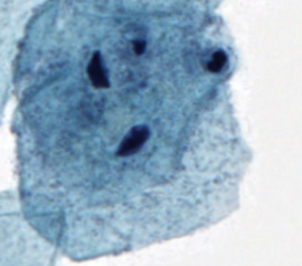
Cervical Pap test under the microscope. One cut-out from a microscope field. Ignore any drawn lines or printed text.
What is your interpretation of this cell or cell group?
This shows superficial squamous cell(s).